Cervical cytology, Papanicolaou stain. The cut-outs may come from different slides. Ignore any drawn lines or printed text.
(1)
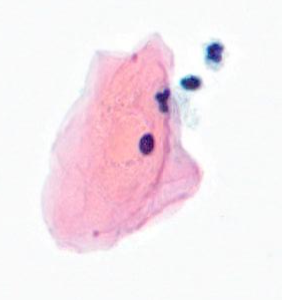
Finding: superficial squamous cell(s)
Category: normal cellular component
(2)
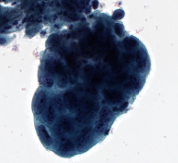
Finding: high-grade squamous intraepithelial lesion (HSIL)
Category: epithelial cell abnormality, squamous
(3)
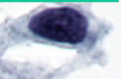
Finding: ASC-H
Category: epithelial cell abnormality, squamous
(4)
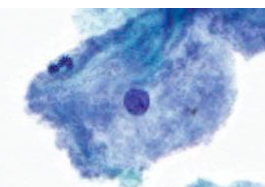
Finding: Gardnerella vaginalis
Category: organism